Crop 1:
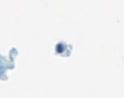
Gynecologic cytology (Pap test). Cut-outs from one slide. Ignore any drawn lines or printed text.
Seen here: Trichomonas vaginalis (category: organism).
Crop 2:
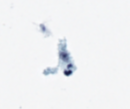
The finding here is Trichomonas vaginalis.
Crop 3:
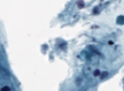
Trichomonas vaginalis. Category: organism.
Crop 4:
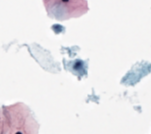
This shows Trichomonas vaginalis.
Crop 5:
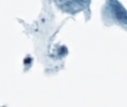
Interpretation: Trichomonas vaginalis.
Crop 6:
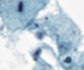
Read as Trichomonas vaginalis.
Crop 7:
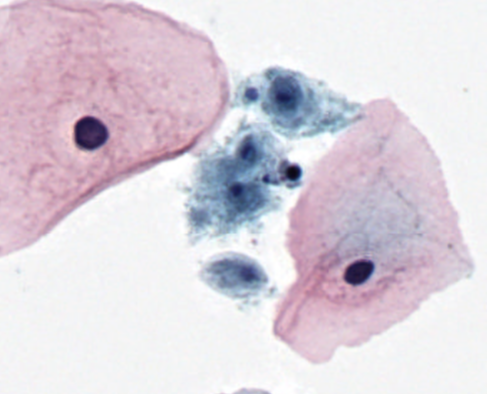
The finding here is Trichomonas vaginalis.
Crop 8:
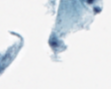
The finding here is Trichomonas vaginalis.